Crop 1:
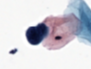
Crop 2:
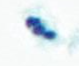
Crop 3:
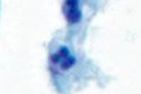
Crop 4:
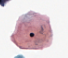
Gynecologic cytology (Pap test).
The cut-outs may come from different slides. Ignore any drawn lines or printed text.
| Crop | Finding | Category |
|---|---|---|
| 1 | atypical glandular cells, favor neoplastic | epithelial cell abnormality, glandular |
| 2 | polymorphonuclear neutrophil(s) | - |
| 3 | polymorphonuclear neutrophil(s) | - |
| 4 | superficial squamous cell(s) | normal cellular component |